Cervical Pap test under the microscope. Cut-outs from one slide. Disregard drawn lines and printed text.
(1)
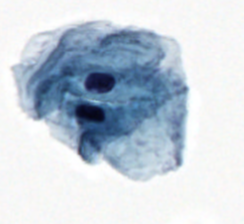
Intermediate squamous cell(s). Category: normal cellular component.
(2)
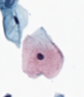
The finding here is superficial squamous cell(s).
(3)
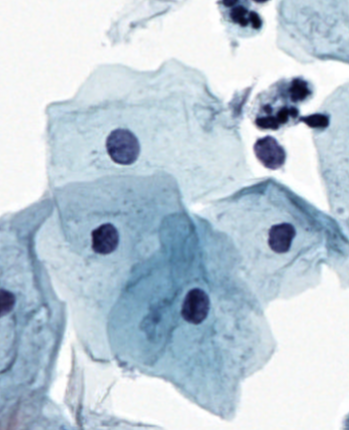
Read as intermediate squamous cell(s).
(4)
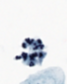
This shows neutrophil(s).
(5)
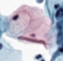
Superficial squamous cell(s). Category: normal cellular component.
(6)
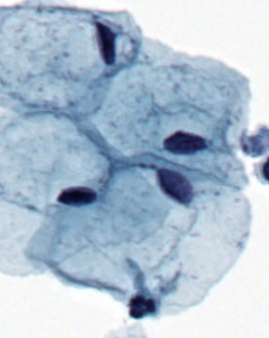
Read as superficial squamous cell(s).
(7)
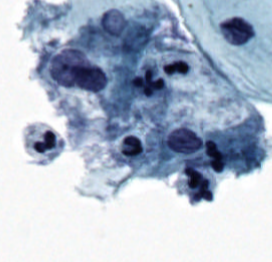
Neutrophil(s).
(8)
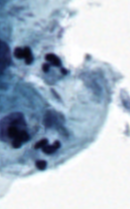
Interpretation: neutrophil(s).